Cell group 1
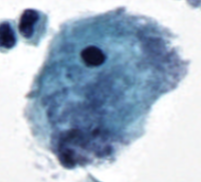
Papanicolaou-stained cervical cytology.
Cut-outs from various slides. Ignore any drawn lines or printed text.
Finding: superficial squamous cell(s)
Category: normal cellular component
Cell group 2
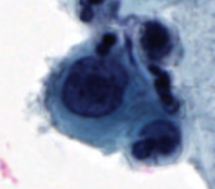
Finding: HSIL
Category: epithelial cell abnormality, squamous
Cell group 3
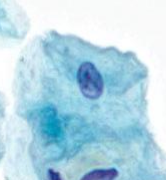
Finding: intermediate squamous cell(s)
Category: normal cellular component
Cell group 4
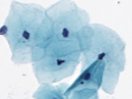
Finding: intermediate squamous cell(s)
Category: normal cellular component
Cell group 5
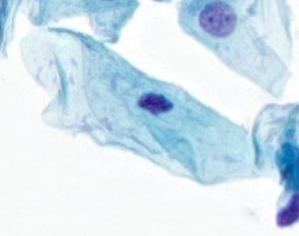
Finding: ASC-US
Category: epithelial cell abnormality, squamous
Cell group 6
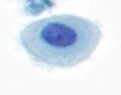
Finding: parabasal cell(s)
Category: normal cellular component
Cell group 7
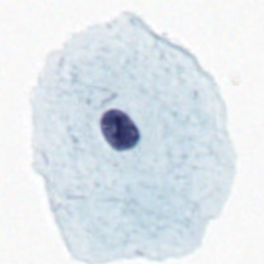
Finding: intermediate squamous cell(s)
Category: normal cellular component
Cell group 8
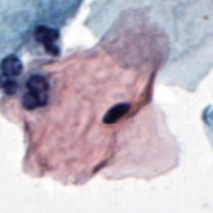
Finding: superficial squamous cell(s)
Category: normal cellular component